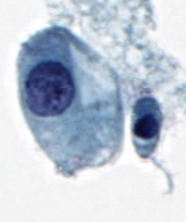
Papanicolaou-stained cervical cytology.
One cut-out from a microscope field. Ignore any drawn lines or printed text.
Parabasal cell(s).